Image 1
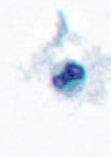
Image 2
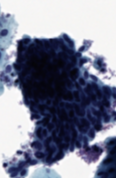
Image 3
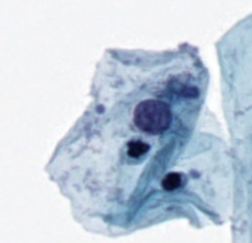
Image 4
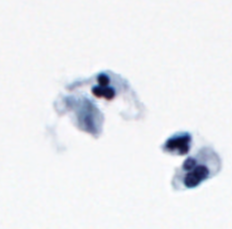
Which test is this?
Pap test, light microscopy.
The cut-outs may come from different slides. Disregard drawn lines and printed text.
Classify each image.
Image 1: polymorphonuclear neutrophil(s)
Image 2: HSIL
Image 3: intermediate squamous cell(s)
Image 4: Trichomonas vaginalis